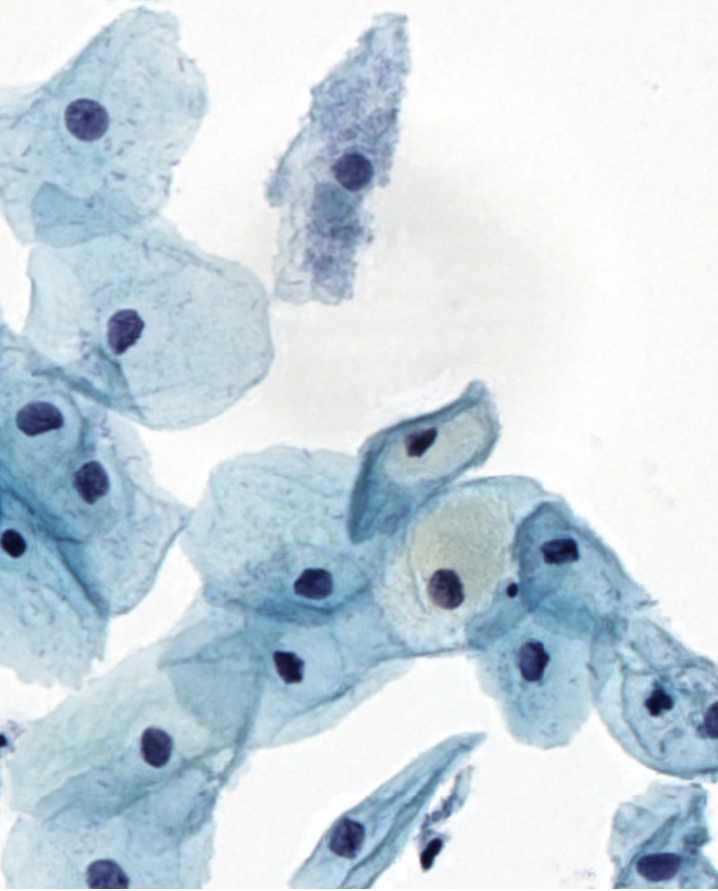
Cervical cytology, Papanicolaou stain.
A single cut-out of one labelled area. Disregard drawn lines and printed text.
Seen here: intermediate squamous cell(s) (category: normal cellular component).